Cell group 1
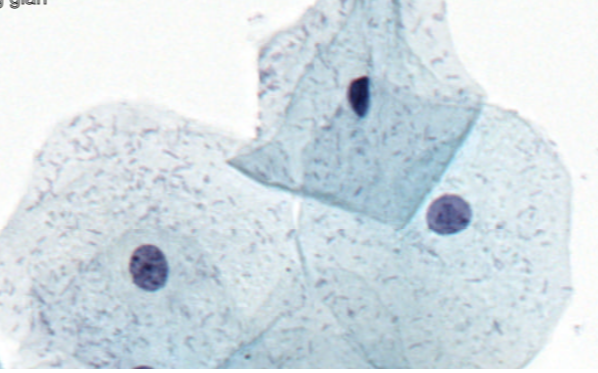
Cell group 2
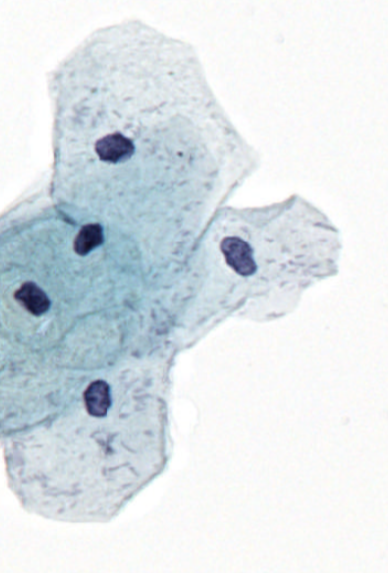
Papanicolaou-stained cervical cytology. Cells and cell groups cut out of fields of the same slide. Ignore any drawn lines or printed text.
{"cell_group_1": "intermediate squamous cell(s)", "cell_group_2": "intermediate squamous cell(s)"}